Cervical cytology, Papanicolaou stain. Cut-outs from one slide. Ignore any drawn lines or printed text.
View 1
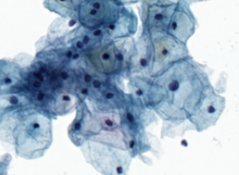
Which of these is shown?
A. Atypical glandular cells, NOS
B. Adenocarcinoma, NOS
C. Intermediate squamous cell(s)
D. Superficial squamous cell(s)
C. Intermediate squamous cell(s)
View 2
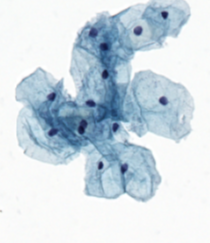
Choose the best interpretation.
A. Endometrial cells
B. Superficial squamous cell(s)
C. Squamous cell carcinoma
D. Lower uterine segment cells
B. Superficial squamous cell(s)